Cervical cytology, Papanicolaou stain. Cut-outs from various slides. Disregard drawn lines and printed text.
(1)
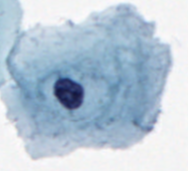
Interpretation: intermediate squamous cell(s).
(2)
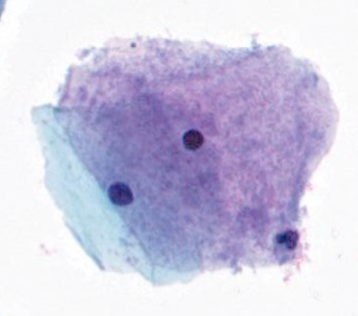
Gardnerella vaginalis.
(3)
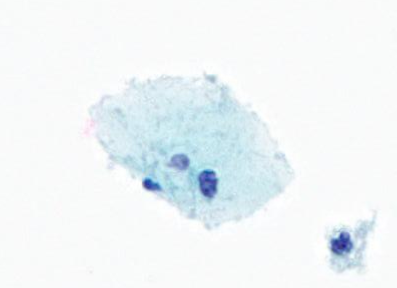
Seen here: superficial squamous cell(s) (category: normal cellular component).
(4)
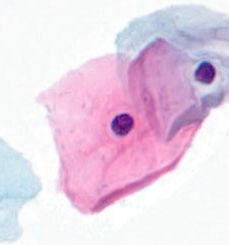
This shows superficial squamous cell(s).